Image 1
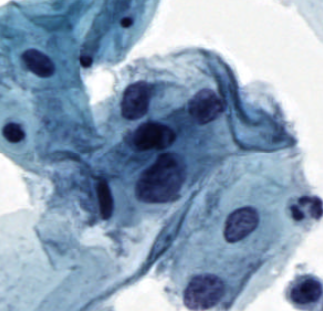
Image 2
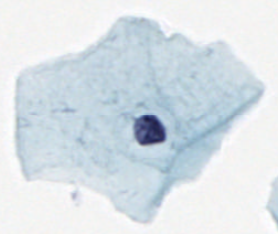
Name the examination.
Cervical cytology, Papanicolaou stain.
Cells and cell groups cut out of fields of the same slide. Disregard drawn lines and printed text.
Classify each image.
Image 1: atypical squamous cells of undetermined significance (ASC-US)
Image 2: intermediate squamous cell(s)